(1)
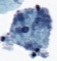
Cervical cytology, Papanicolaou stain.
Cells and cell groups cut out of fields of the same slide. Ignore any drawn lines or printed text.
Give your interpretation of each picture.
Gardnerella vaginalis (shift in flora suggestive of bacterial vaginosis). Category: organism.
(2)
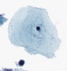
The finding here is intermediate squamous cell(s).
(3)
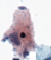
The finding here is superficial squamous cell(s).
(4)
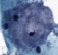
The finding here is Gardnerella vaginalis (shift in flora suggestive of bacterial vaginosis).
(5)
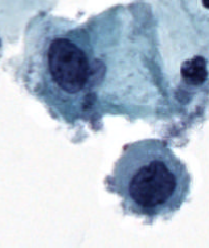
Interpretation: high-grade squamous intraepithelial lesion (HSIL).
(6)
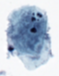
Interpretation: Gardnerella vaginalis (shift in flora suggestive of bacterial vaginosis).
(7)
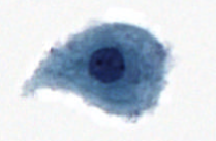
This shows parabasal cell(s).
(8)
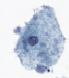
Read as Gardnerella vaginalis (shift in flora suggestive of bacterial vaginosis).